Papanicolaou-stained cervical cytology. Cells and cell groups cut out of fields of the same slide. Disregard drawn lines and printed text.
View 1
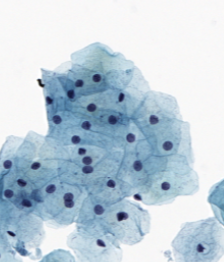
Finding: intermediate squamous cell(s)
Category: normal cellular component
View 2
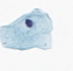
Finding: intermediate squamous cell(s)
Category: normal cellular component
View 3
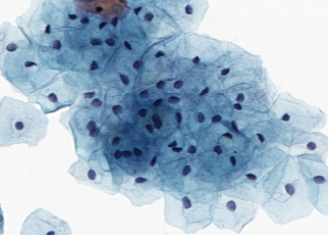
Finding: intermediate squamous cell(s)
Category: normal cellular component
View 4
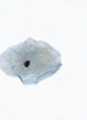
Finding: superficial squamous cell(s)
Category: normal cellular component
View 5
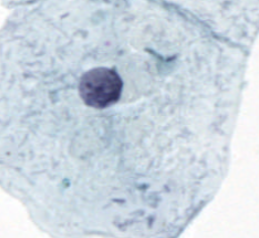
Finding: intermediate squamous cell(s)
Category: normal cellular component